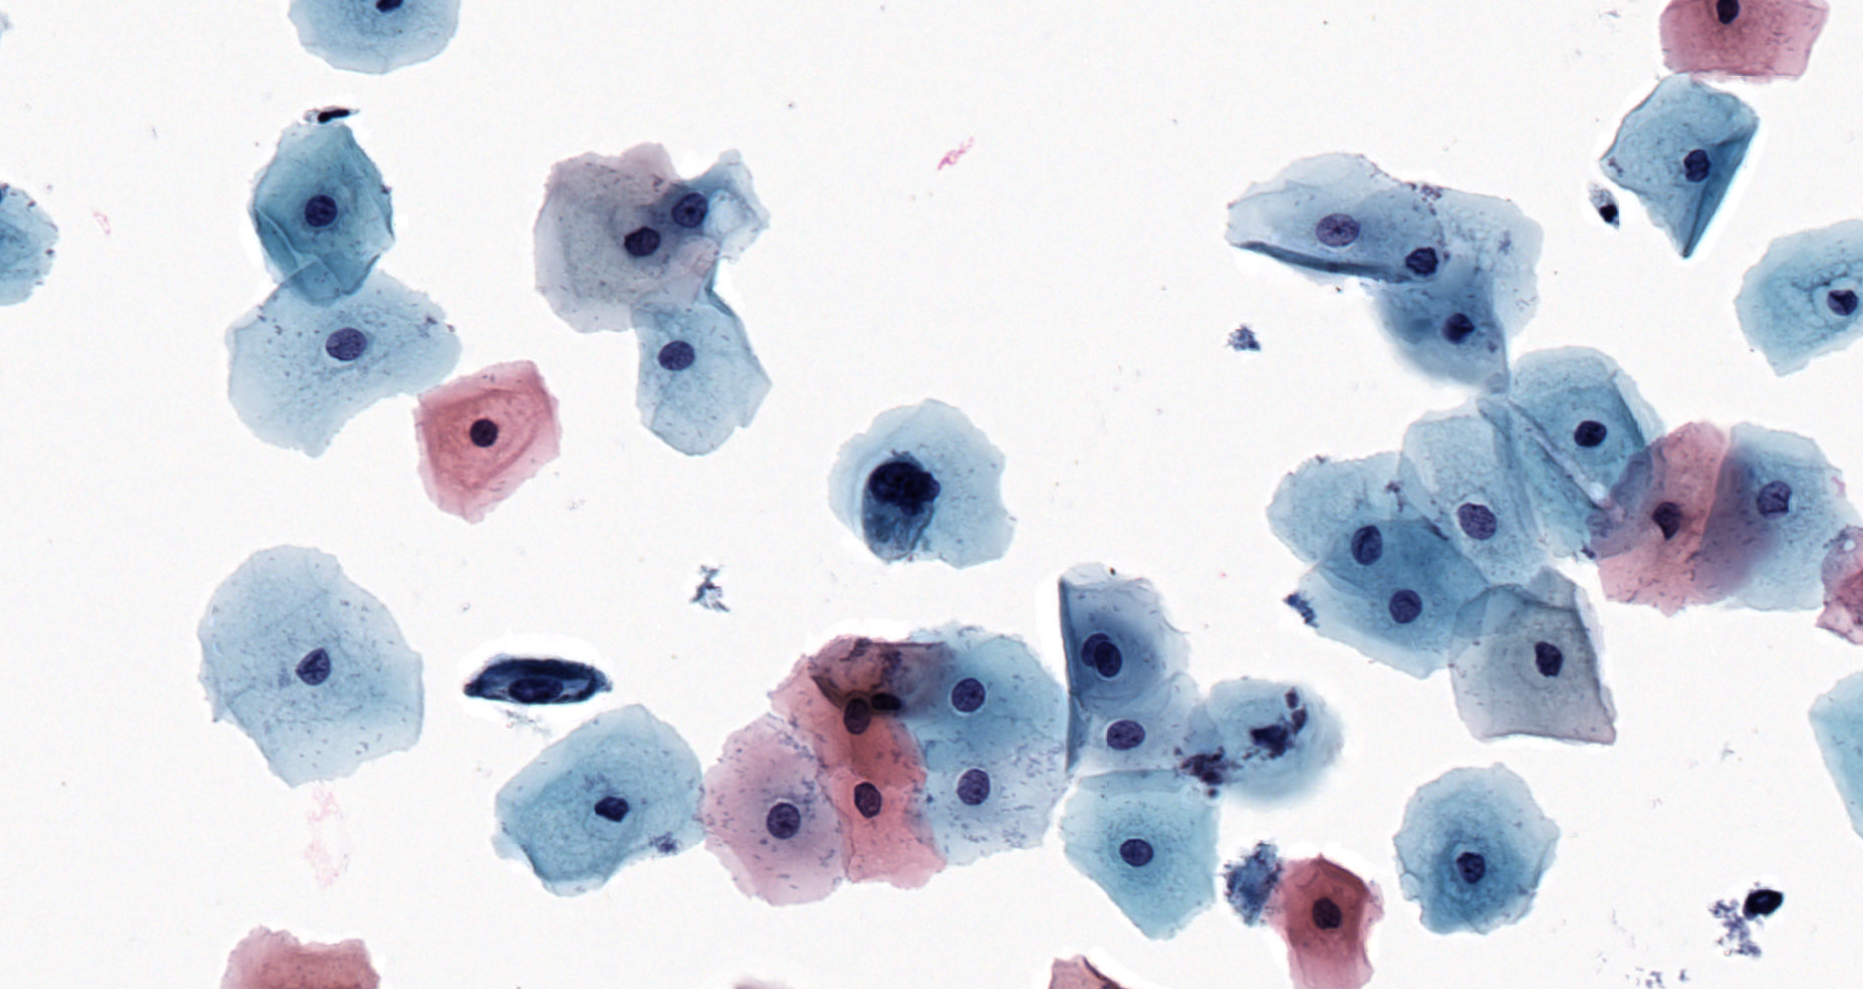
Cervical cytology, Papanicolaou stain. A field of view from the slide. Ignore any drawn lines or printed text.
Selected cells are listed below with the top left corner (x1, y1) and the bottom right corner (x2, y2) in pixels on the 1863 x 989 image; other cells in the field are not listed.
1. Superficial squamous cell(s): x1=389, y1=341, x2=587, y2=543
2. Superficial squamous cell(s): x1=473, y1=699, x2=723, y2=925
3. Intermediate squamous cell(s): x1=884, y1=599, x2=1085, y2=883
4. Intermediate squamous cell(s): x1=1427, y1=544, x2=1643, y2=775
5. Intermediate squamous cell(s): x1=1589, y1=51, x2=1801, y2=266